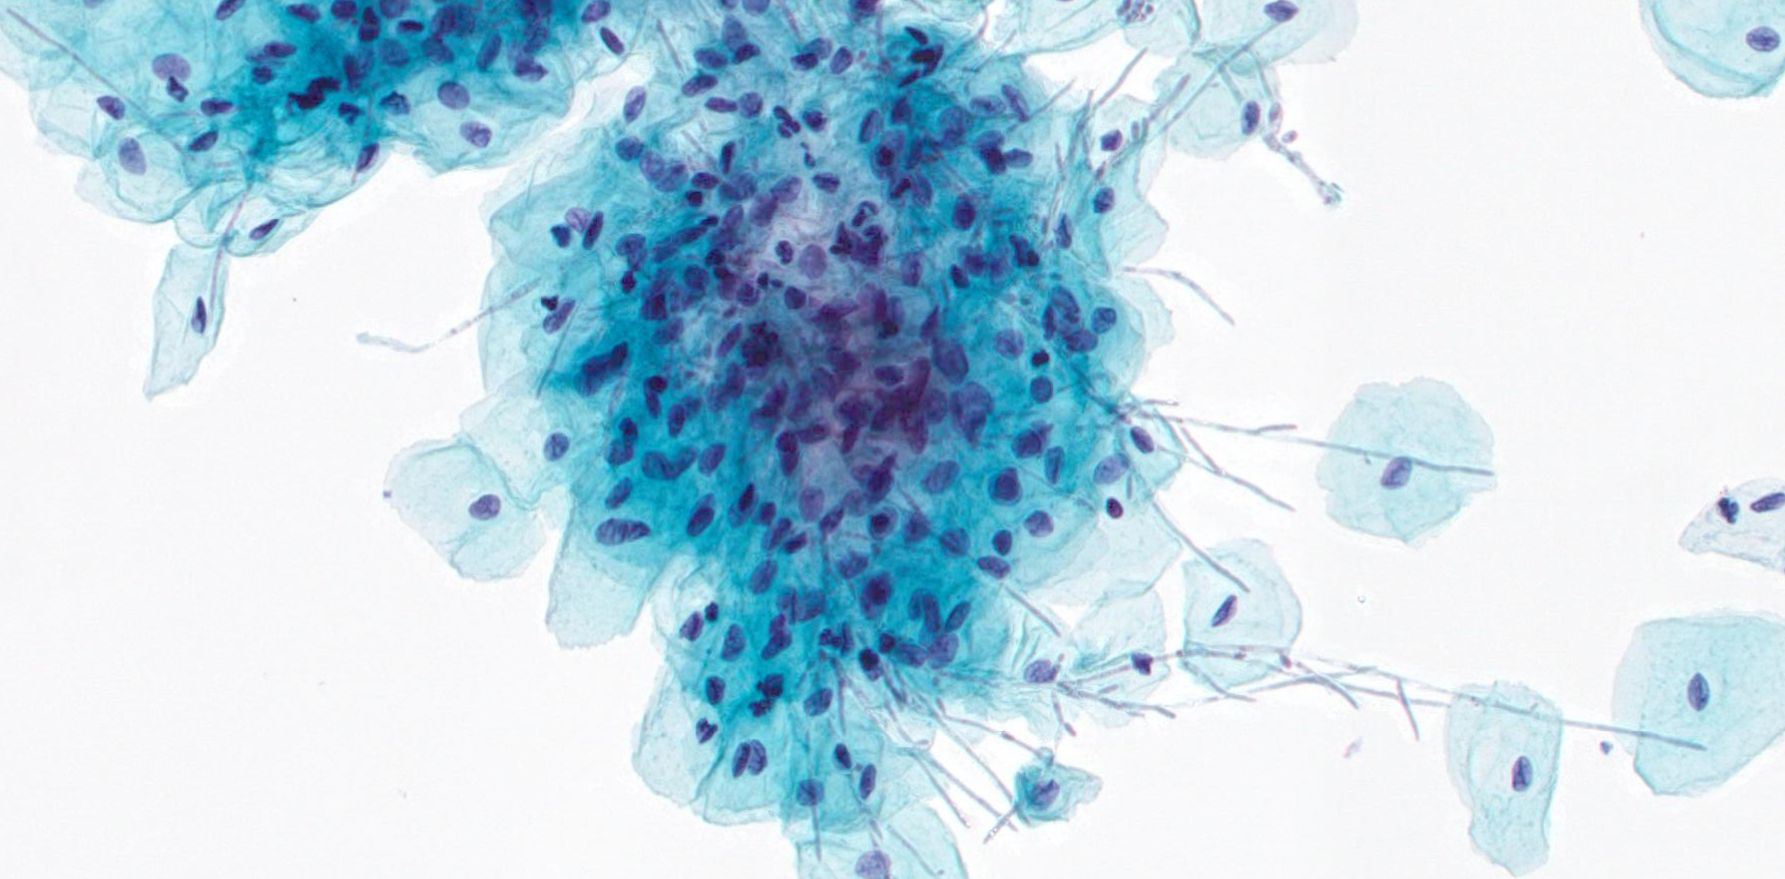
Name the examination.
Papanicolaou-stained cervical cytology.
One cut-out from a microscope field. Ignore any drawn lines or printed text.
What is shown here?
Seen here: Candida spp. (category: organism).